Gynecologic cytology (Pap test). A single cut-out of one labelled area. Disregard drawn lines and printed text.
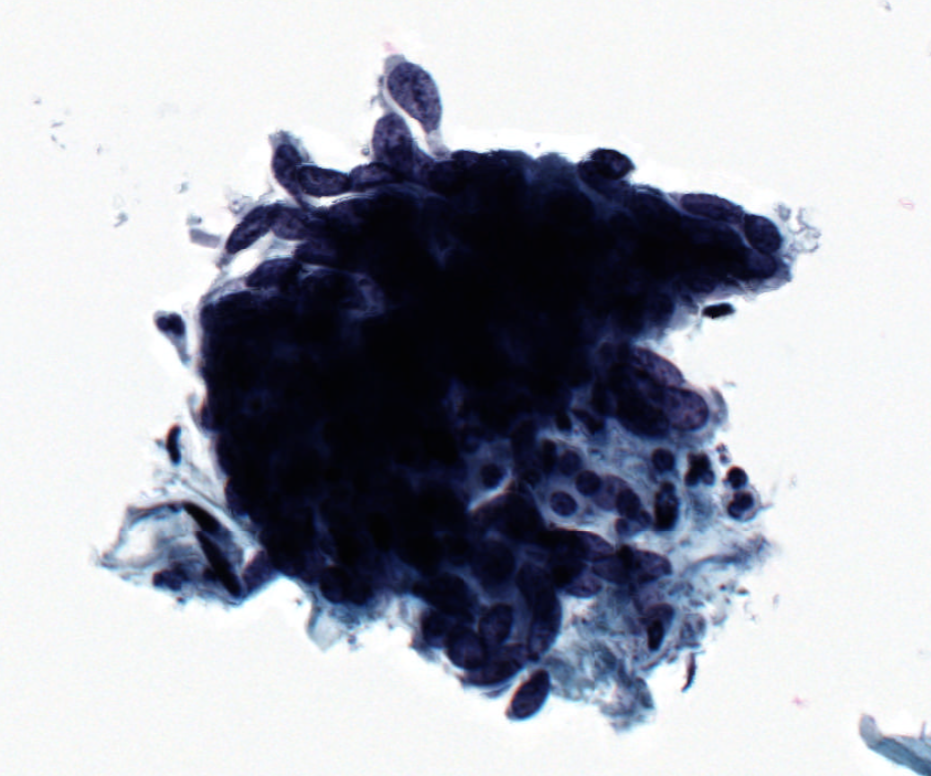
Adenocarcinoma, not otherwise specified. Category: epithelial cell abnormality, glandular.